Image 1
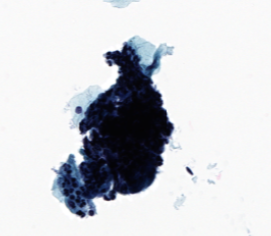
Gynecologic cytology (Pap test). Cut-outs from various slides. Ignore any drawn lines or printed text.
Finding: ASC-US
Category: epithelial cell abnormality, squamous
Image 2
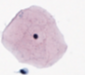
Finding: superficial squamous cell(s)
Category: normal cellular component
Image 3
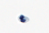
Finding: neutrophil(s)
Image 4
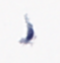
Finding: endocervical glandular cell(s)
Category: normal cellular component
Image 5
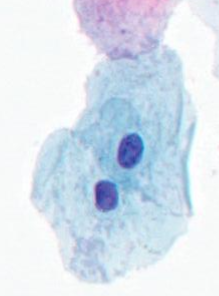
Finding: intermediate squamous cell(s)
Category: normal cellular component